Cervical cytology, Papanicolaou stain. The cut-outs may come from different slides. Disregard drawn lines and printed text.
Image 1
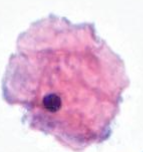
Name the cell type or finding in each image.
This shows superficial squamous cell(s).
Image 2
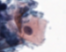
Seen here: keratotic change (category: non-neoplastic finding).
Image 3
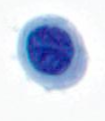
High-grade squamous intraepithelial lesion (HSIL). Category: epithelial cell abnormality, squamous.
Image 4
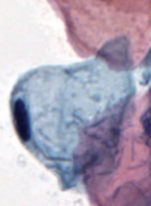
The finding here is intermediate squamous cell(s).
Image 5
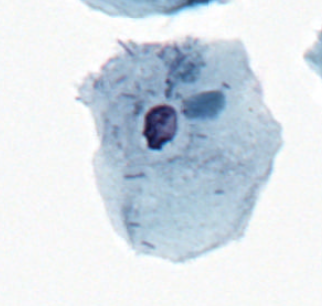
Read as intermediate squamous cell(s).
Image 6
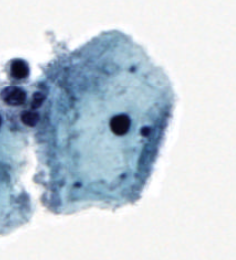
Interpretation: superficial squamous cell(s).
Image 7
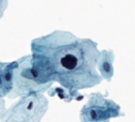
Atypical squamous cells of undetermined significance (ASC-US).
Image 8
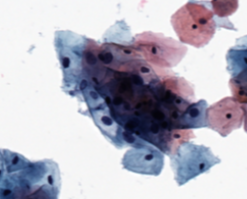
The finding here is atypical squamous cells of undetermined significance (ASC-US).